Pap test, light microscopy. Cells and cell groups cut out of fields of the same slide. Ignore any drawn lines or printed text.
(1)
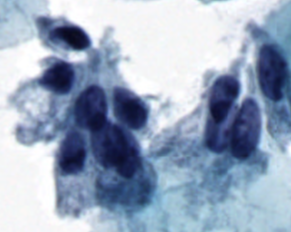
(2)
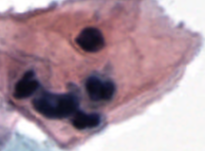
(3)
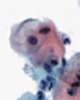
Image 1: endocervical glandular cell(s)
Image 2: superficial squamous cell(s)
Image 3: intermediate squamous cell(s)